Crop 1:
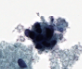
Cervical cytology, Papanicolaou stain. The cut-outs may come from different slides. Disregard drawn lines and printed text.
HSIL. Category: epithelial cell abnormality, squamous.
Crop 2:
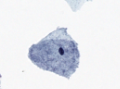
Gardnerella vaginalis (shift in flora suggestive of bacterial vaginosis).
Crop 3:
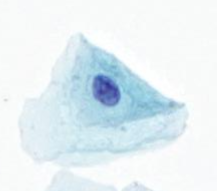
This shows intermediate squamous cell(s).
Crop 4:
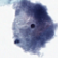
Read as Gardnerella vaginalis (shift in flora suggestive of bacterial vaginosis).
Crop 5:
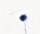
Polymorphonuclear neutrophil(s).
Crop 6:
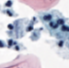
Read as Trichomonas vaginalis.
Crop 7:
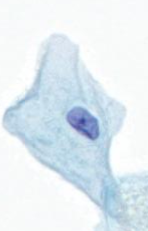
The finding here is intermediate squamous cell(s).
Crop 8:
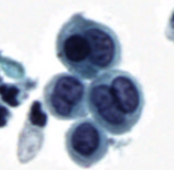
Atypical squamous cells, cannot exclude HSIL (ASC-H).